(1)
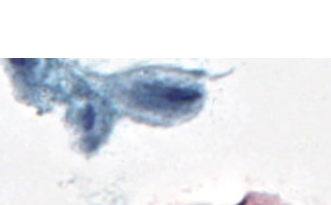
Papanicolaou-stained cervical cytology.
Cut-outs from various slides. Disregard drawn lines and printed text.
Finding: Trichomonas vaginalis
Category: organism
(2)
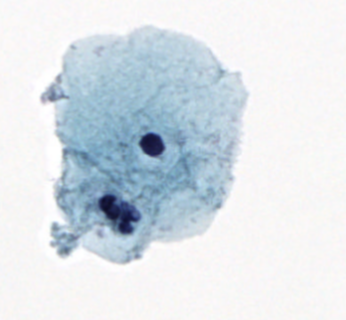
Finding: intermediate squamous cell(s)
Category: normal cellular component